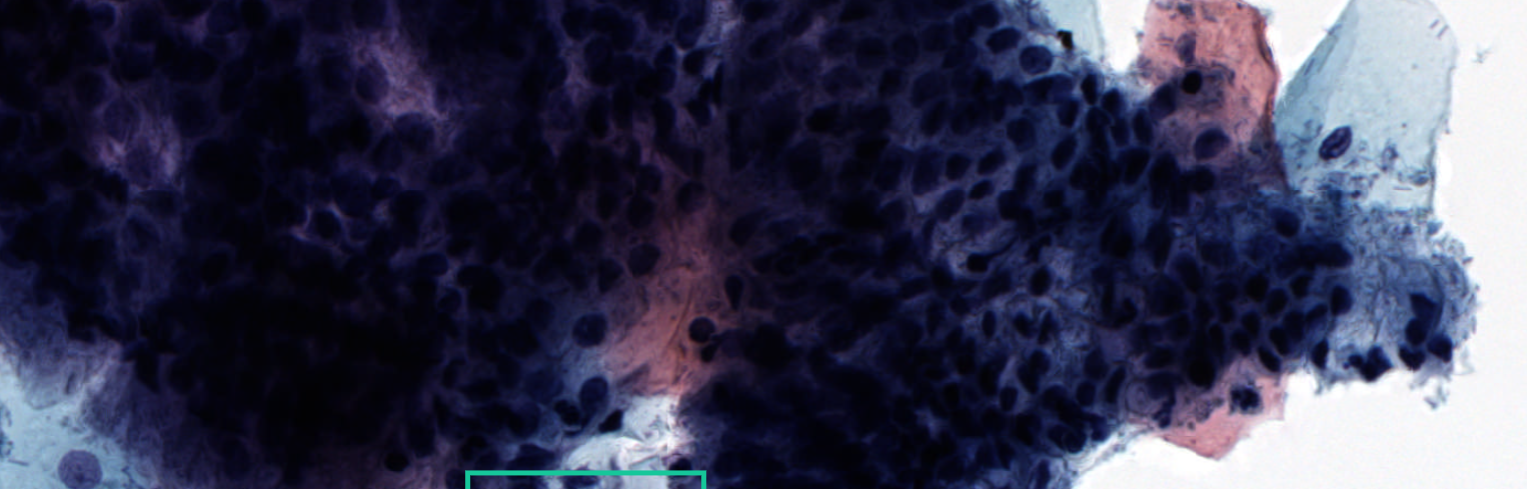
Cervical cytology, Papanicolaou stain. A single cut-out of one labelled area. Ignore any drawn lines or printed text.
Seen here: endocervical glandular cell(s) (category: normal cellular component).